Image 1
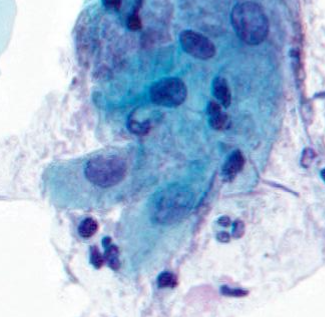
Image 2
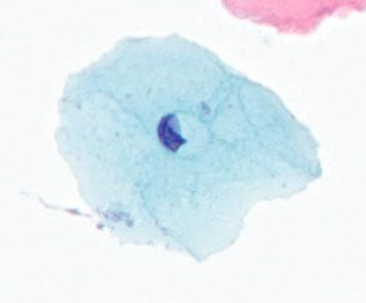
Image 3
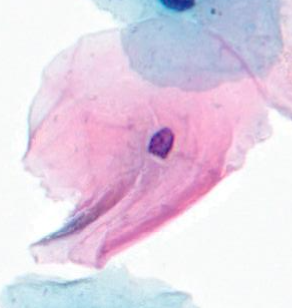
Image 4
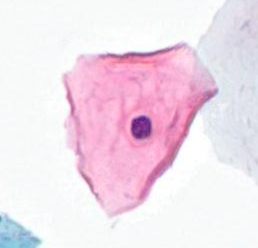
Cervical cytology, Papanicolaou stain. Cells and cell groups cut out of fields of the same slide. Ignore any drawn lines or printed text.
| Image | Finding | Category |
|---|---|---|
| 1 | Gardnerella vaginalis | organism |
| 2 | intermediate squamous cell(s) | normal cellular component |
| 3 | superficial squamous cell(s) | normal cellular component |
| 4 | superficial squamous cell(s) | normal cellular component |